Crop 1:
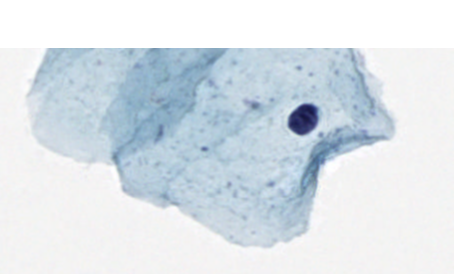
Pap test, light microscopy.
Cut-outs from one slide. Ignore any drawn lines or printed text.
{"finding": "intermediate squamous cell(s)", "category": "normal cellular component"}
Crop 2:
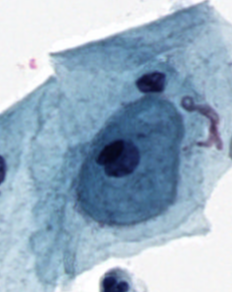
{"finding": "squamous metaplasia", "category": "non-neoplastic finding"}
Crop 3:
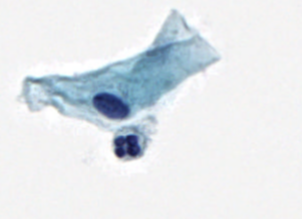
{"finding": "intermediate squamous cell(s)", "category": "normal cellular component"}
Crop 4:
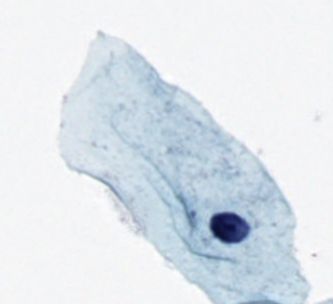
{"finding": "intermediate squamous cell(s)", "category": "normal cellular component"}
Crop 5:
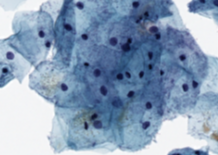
{"finding": "Gardnerella vaginalis", "category": "organism"}